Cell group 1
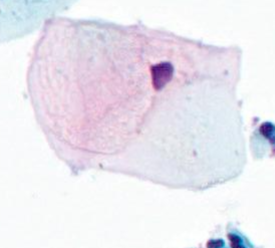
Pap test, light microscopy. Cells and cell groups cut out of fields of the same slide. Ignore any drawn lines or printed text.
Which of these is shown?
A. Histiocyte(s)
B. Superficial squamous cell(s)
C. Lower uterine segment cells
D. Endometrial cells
B. Superficial squamous cell(s)
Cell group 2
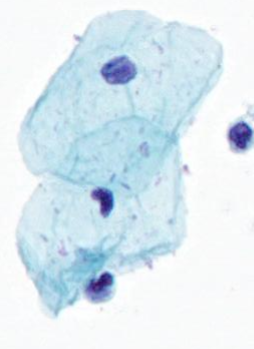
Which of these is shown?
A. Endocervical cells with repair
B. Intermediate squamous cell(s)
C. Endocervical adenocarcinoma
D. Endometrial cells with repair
B. Intermediate squamous cell(s)
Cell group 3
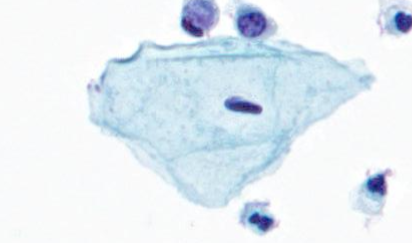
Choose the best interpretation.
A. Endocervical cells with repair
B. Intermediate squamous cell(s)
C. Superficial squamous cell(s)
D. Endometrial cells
C. Superficial squamous cell(s)